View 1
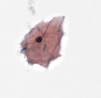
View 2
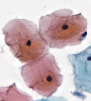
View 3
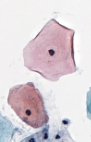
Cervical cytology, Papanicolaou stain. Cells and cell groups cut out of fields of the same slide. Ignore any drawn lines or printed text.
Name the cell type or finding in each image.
View 1: superficial squamous cell(s)
View 2: superficial squamous cell(s)
View 3: superficial squamous cell(s)